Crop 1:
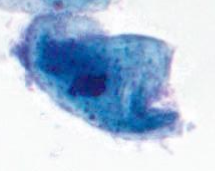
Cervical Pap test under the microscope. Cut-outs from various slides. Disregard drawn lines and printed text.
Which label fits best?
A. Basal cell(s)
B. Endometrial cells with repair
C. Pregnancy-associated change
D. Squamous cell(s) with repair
D. Squamous cell(s) with repair
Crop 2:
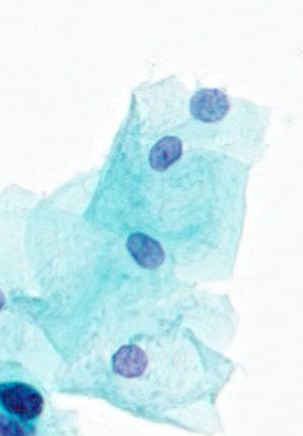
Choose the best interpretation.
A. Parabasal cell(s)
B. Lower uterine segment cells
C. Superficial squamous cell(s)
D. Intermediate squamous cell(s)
D. Intermediate squamous cell(s)
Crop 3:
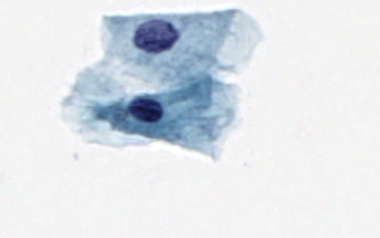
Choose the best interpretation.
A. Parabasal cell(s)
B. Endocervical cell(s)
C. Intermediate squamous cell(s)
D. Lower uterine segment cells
C. Intermediate squamous cell(s)